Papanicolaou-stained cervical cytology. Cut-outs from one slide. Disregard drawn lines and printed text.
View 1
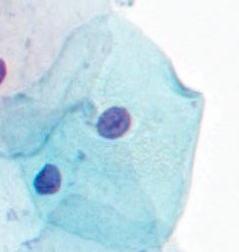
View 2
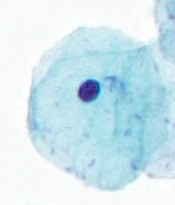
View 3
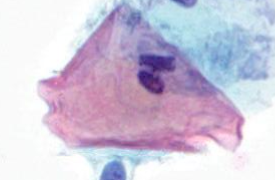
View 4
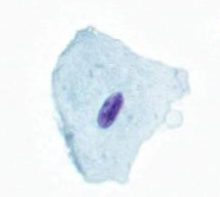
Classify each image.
View 1: intermediate squamous cell(s)
View 2: superficial squamous cell(s)
View 3: superficial squamous cell(s)
View 4: intermediate squamous cell(s)